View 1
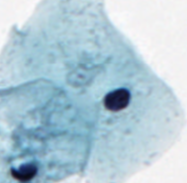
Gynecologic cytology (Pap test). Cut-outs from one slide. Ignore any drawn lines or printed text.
Read as superficial squamous cell(s).
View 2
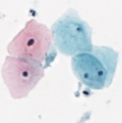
Interpretation: superficial squamous cell(s).